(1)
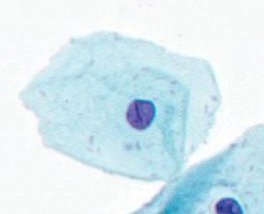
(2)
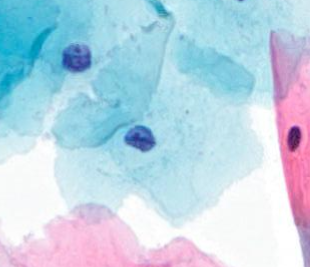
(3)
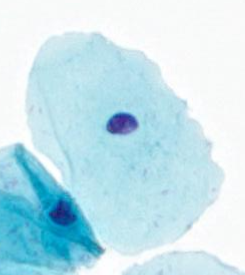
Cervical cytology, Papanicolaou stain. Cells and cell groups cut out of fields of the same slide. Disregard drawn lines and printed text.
Image 1: intermediate squamous cell(s)
Image 2: intermediate squamous cell(s)
Image 3: superficial squamous cell(s)